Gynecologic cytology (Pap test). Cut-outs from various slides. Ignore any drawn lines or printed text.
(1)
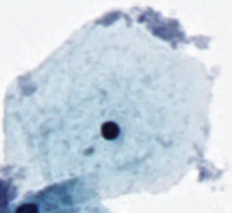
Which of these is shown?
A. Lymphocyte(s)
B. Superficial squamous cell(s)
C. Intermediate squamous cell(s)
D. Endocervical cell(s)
B. Superficial squamous cell(s)
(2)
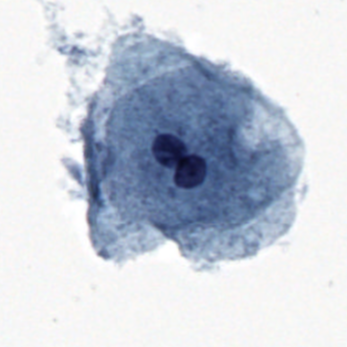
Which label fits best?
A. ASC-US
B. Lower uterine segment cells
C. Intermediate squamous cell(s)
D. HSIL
C. Intermediate squamous cell(s)
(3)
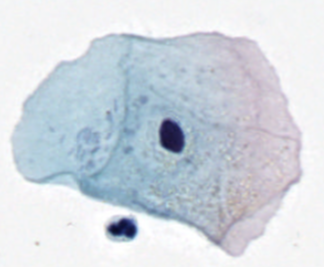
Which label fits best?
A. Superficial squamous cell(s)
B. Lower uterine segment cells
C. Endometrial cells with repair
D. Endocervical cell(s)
A. Superficial squamous cell(s)